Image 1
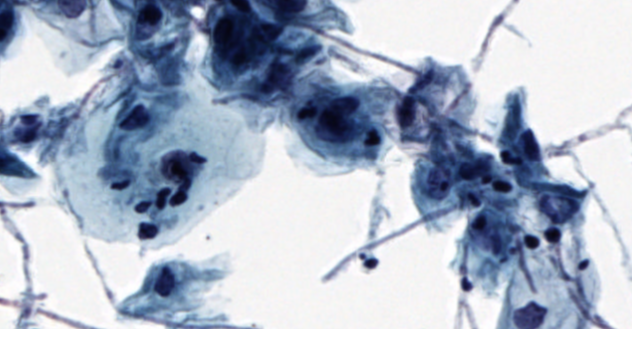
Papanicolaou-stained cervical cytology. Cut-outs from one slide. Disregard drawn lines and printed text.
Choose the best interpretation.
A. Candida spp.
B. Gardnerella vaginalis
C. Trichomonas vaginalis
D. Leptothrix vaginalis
A. Candida spp.
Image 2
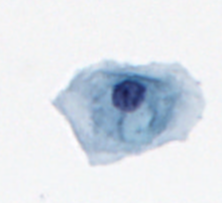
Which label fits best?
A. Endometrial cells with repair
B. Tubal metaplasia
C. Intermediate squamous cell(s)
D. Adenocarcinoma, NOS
C. Intermediate squamous cell(s)
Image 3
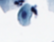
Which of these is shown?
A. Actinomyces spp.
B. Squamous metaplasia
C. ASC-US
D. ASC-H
B. Squamous metaplasia